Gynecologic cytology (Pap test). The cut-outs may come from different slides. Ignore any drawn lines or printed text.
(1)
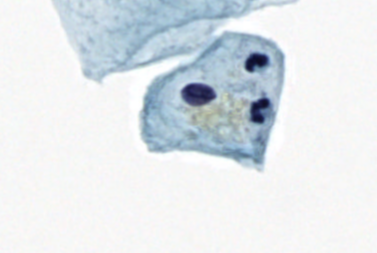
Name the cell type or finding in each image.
Intermediate squamous cell(s). Category: normal cellular component.
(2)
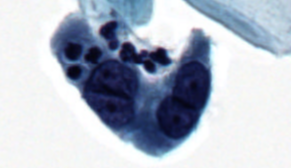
Seen here: atypical glandular cells, favor neoplastic (category: epithelial cell abnormality, glandular).
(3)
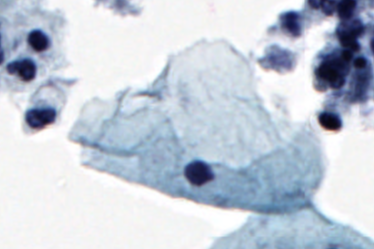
This shows superficial squamous cell(s).
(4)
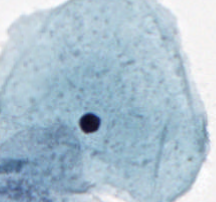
Interpretation: superficial squamous cell(s).
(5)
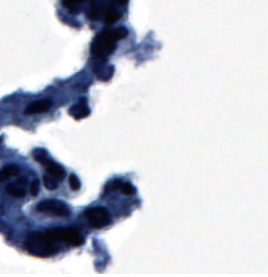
Read as neutrophil(s).